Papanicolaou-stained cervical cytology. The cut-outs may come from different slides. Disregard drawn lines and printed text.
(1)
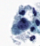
{"finding": "ASC-US", "category": "epithelial cell abnormality, squamous"}
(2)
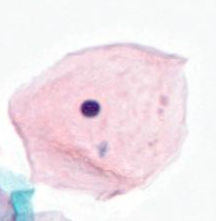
{"finding": "superficial squamous cell(s)", "category": "normal cellular component"}
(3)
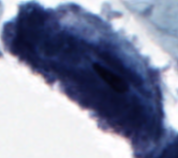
{"finding": "Gardnerella vaginalis", "category": "organism"}
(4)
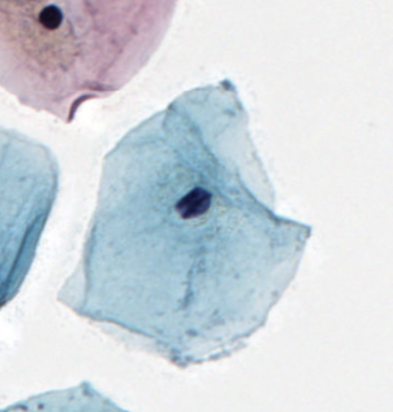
{"finding": "intermediate squamous cell(s)", "category": "normal cellular component"}
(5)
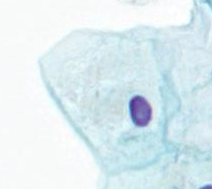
{"finding": "intermediate squamous cell(s)", "category": "normal cellular component"}